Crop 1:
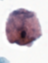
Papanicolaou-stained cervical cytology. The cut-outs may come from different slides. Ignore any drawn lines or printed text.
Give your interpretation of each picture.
Superficial squamous cell(s). Category: normal cellular component.
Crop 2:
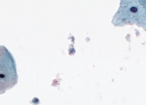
The finding here is Trichomonas vaginalis.
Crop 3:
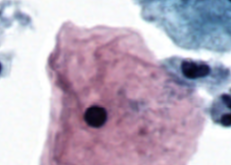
The finding here is superficial squamous cell(s).